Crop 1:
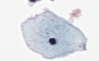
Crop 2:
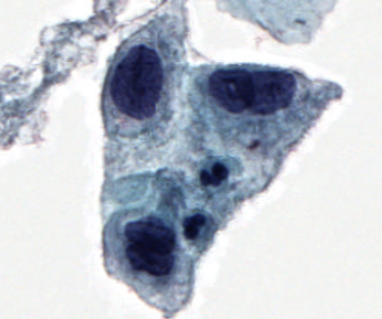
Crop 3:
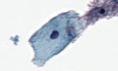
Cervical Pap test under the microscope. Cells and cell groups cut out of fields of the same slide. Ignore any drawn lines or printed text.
{"crop_1": "superficial squamous cell(s)", "crop_2": "HSIL", "crop_3": "intermediate squamous cell(s)"}